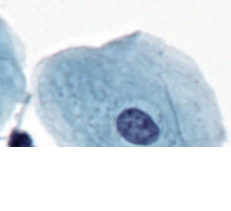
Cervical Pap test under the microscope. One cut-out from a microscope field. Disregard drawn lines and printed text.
Interpretation: intermediate squamous cell(s).